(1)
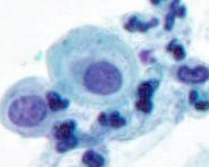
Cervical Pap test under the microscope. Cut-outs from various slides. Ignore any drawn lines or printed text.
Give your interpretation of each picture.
Interpretation: squamous metaplasia.
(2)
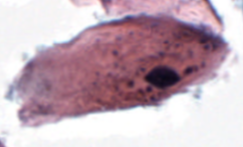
Superficial squamous cell(s).